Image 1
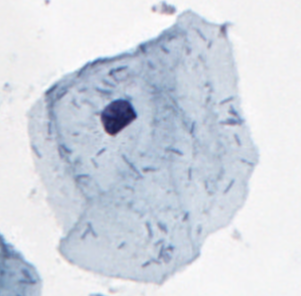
Cervical Pap test under the microscope.
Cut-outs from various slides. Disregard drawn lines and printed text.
This shows intermediate squamous cell(s).
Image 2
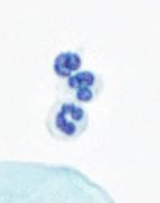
The finding here is neutrophil(s).
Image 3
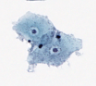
Squamous cell(s) with a perinuclear halo.
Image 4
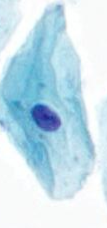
Intermediate squamous cell(s). Category: normal cellular component.
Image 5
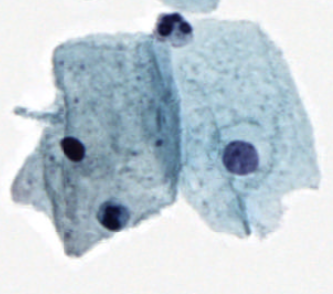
Interpretation: intermediate squamous cell(s).
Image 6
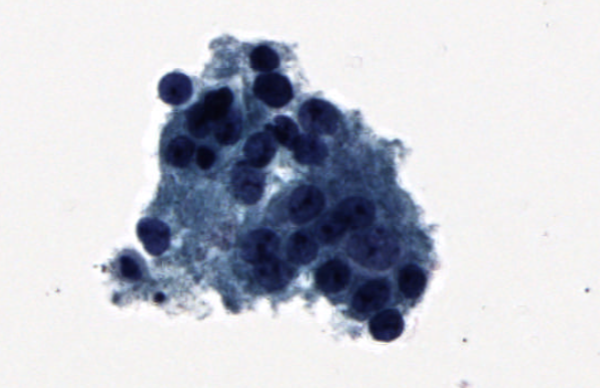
Seen here: adenocarcinoma, not otherwise specified (category: epithelial cell abnormality, glandular).
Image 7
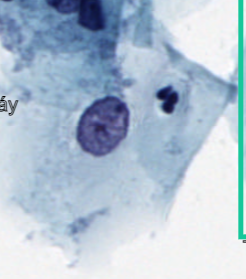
Intermediate squamous cell(s). Category: normal cellular component.
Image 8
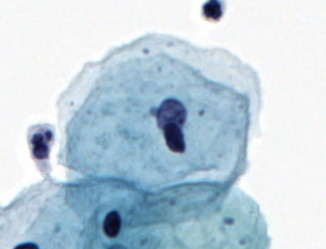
Interpretation: intermediate squamous cell(s).